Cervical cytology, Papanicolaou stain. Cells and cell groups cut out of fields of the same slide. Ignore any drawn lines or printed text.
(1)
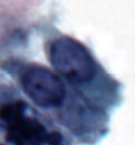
{"finding": "endocervical cell(s)", "category": "normal cellular component"}
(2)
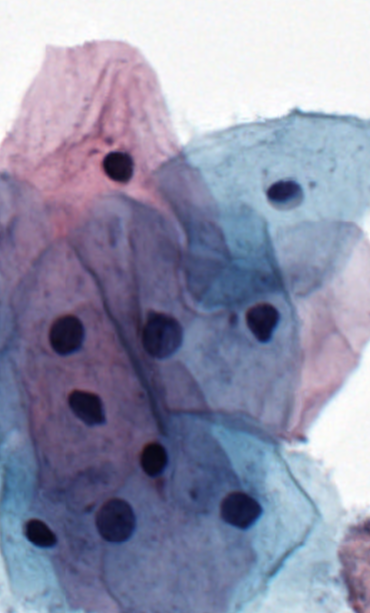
{"finding": "superficial squamous cell(s)", "category": "normal cellular component"}
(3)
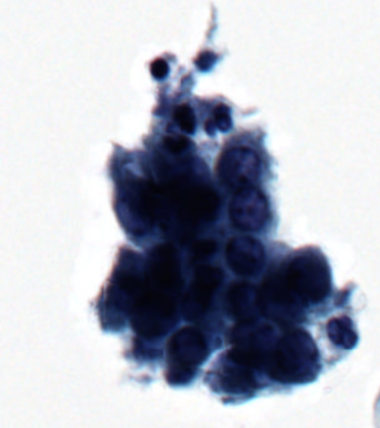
{"finding": "endocervical cell(s)", "category": "normal cellular component"}